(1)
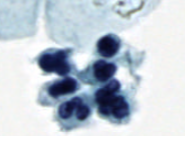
Papanicolaou-stained cervical cytology.
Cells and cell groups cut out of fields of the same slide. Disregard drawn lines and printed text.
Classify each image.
Neutrophil(s).
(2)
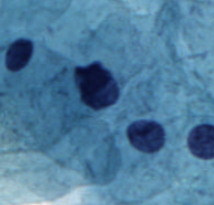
This shows intermediate squamous cell(s).
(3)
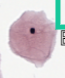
Superficial squamous cell(s).
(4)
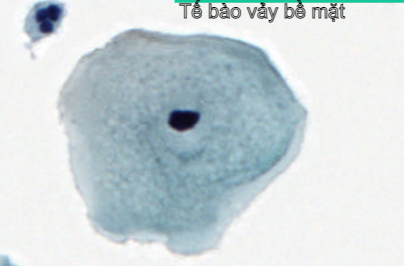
The finding here is superficial squamous cell(s).
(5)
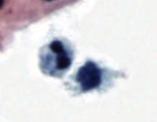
Read as neutrophil(s).
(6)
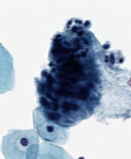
Interpretation: endocervical cell(s).
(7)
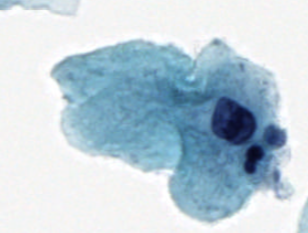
Intermediate squamous cell(s). Category: normal cellular component.
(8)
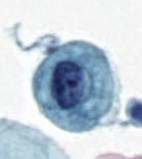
Parabasal cell(s).